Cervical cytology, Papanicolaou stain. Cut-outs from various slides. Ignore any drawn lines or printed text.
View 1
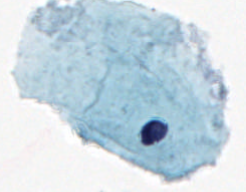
This shows superficial squamous cell(s).
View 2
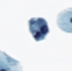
Endocervical cell(s). Category: normal cellular component.
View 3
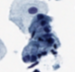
Seen here: endocervical cell(s) (category: normal cellular component).
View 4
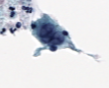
The finding here is HSV-infected cell(s).
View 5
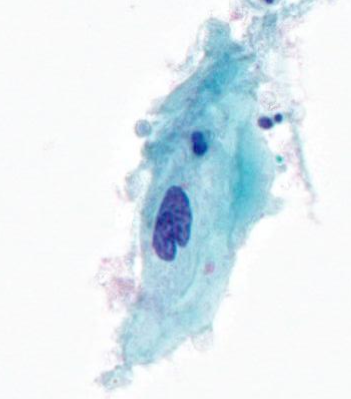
Seen here: LSIL (category: epithelial cell abnormality, squamous).
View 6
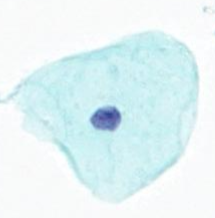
Read as intermediate squamous cell(s).
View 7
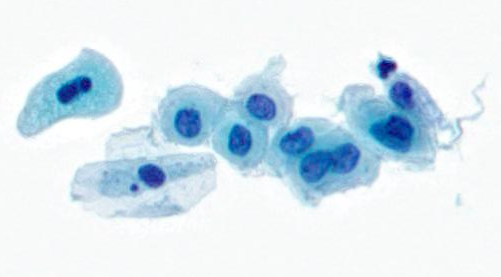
Squamous metaplasia. Category: non-neoplastic finding.
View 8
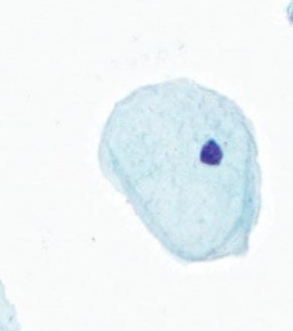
Read as superficial squamous cell(s).